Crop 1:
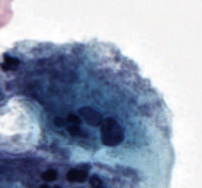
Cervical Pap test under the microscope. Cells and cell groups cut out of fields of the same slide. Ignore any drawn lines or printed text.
Finding: intermediate squamous cell(s)
Category: normal cellular component
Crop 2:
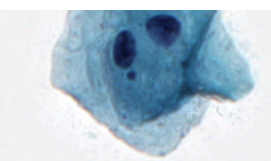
Finding: intermediate squamous cell(s)
Category: normal cellular component
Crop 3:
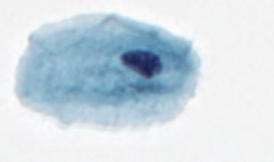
Finding: intermediate squamous cell(s)
Category: normal cellular component
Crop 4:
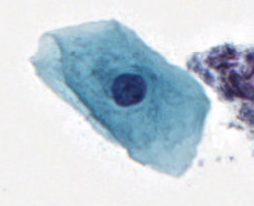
Finding: intermediate squamous cell(s)
Category: normal cellular component
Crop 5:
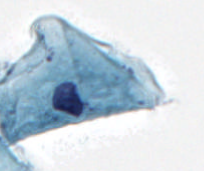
Finding: intermediate squamous cell(s)
Category: normal cellular component
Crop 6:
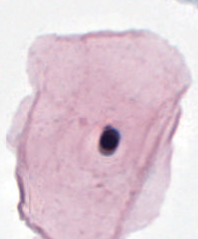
Finding: superficial squamous cell(s)
Category: normal cellular component
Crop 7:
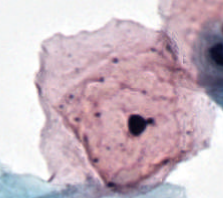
Finding: superficial squamous cell(s)
Category: normal cellular component
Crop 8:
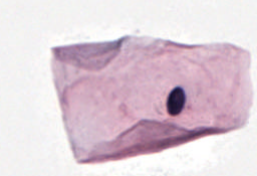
Finding: superficial squamous cell(s)
Category: normal cellular component